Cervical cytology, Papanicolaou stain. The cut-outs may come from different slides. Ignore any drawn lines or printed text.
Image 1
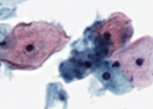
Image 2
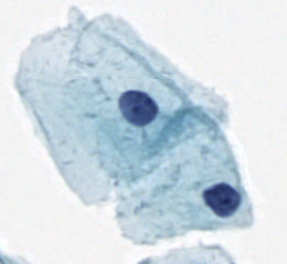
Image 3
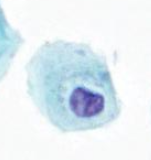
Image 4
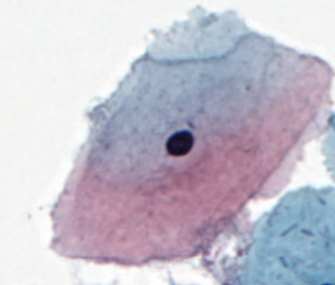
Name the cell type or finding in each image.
Image 1: Trichomonas vaginalis
Image 2: intermediate squamous cell(s)
Image 3: ASC-US
Image 4: superficial squamous cell(s)